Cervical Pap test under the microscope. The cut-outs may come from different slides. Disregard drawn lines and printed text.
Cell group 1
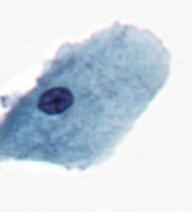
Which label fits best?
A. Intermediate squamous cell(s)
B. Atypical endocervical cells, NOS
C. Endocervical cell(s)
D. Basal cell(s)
A. Intermediate squamous cell(s)
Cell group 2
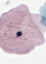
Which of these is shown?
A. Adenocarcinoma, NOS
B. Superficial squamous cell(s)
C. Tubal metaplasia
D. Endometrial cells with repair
B. Superficial squamous cell(s)